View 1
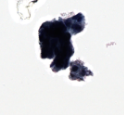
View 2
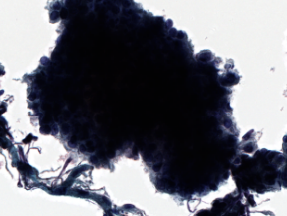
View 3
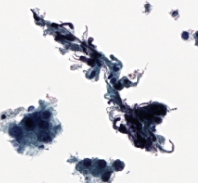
Cervical Pap test under the microscope.
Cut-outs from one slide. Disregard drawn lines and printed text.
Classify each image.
View 1: high-grade squamous intraepithelial lesion (HSIL)
View 2: high-grade squamous intraepithelial lesion (HSIL)
View 3: high-grade squamous intraepithelial lesion (HSIL)